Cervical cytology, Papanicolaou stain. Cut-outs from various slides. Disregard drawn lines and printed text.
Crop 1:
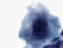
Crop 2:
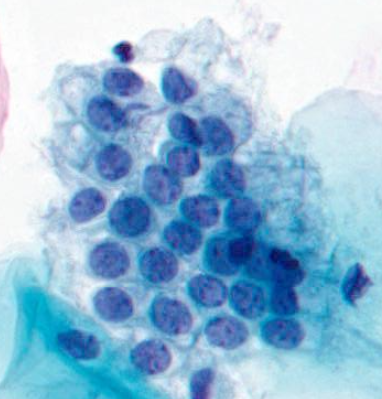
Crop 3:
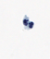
Crop 1: low-grade squamous intraepithelial lesion (LSIL)
Crop 2: endocervical glandular cell(s)
Crop 3: polymorphonuclear neutrophil(s)